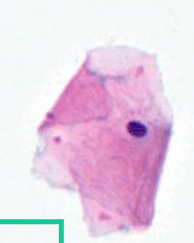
Papanicolaou-stained cervical cytology.
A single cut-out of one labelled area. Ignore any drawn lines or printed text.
Finding: superficial squamous cell(s)
Category: normal cellular component